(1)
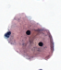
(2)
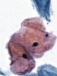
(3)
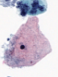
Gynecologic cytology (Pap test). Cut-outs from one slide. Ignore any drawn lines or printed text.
Image 1: superficial squamous cell(s)
Image 2: superficial squamous cell(s)
Image 3: superficial squamous cell(s)